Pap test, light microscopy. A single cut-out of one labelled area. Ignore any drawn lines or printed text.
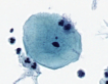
Superficial squamous cell(s). Category: normal cellular component.